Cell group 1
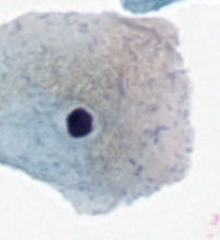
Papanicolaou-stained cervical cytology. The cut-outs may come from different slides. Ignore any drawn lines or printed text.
Finding: superficial squamous cell(s)
Category: normal cellular component
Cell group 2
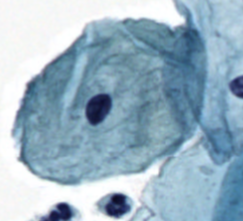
Finding: intermediate squamous cell(s)
Category: normal cellular component
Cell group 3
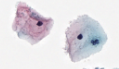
Finding: superficial squamous cell(s)
Category: normal cellular component
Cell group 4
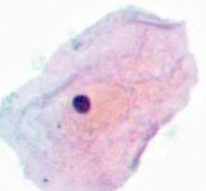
Finding: superficial squamous cell(s)
Category: normal cellular component
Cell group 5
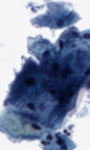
Finding: Gardnerella vaginalis (shift in flora suggestive of bacterial vaginosis)
Category: organism
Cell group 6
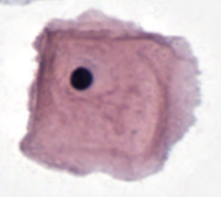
Finding: superficial squamous cell(s)
Category: normal cellular component
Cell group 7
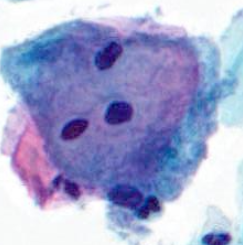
Finding: Gardnerella vaginalis (shift in flora suggestive of bacterial vaginosis)
Category: organism
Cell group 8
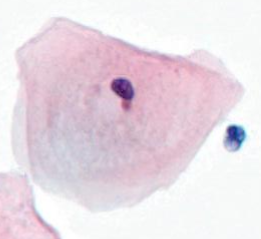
Finding: superficial squamous cell(s)
Category: normal cellular component